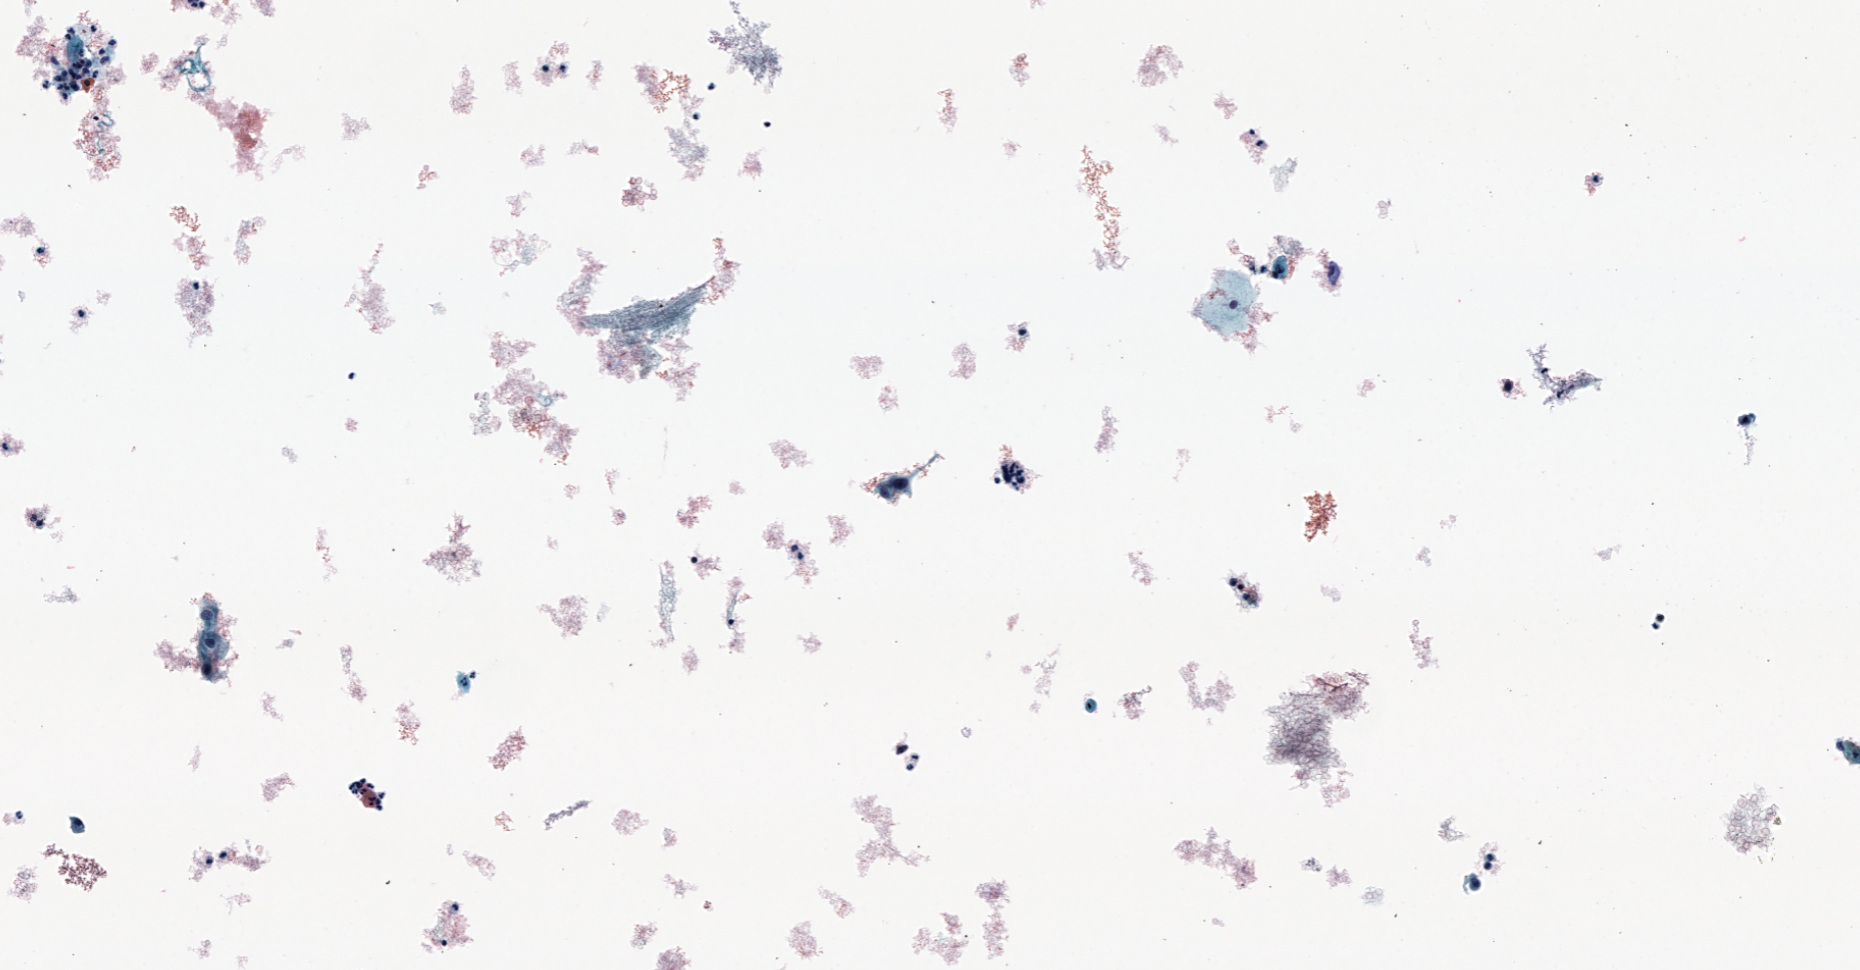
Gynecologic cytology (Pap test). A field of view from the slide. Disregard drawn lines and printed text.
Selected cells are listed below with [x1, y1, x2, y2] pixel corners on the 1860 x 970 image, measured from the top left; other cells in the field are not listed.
- [160, 594, 260, 702]: ASC-US
- [739, 106, 800, 165]: lymphocyte(s)
- [830, 411, 998, 583]: HSIL
- [1060, 685, 1113, 732]: squamous metaplasia